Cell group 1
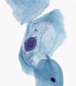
Papanicolaou-stained cervical cytology.
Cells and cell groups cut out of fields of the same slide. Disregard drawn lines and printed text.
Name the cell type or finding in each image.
This shows low-grade squamous intraepithelial lesion (LSIL).
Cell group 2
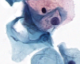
Low-grade squamous intraepithelial lesion (LSIL).
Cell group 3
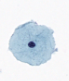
Seen here: intermediate squamous cell(s) (category: normal cellular component).